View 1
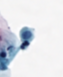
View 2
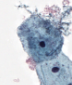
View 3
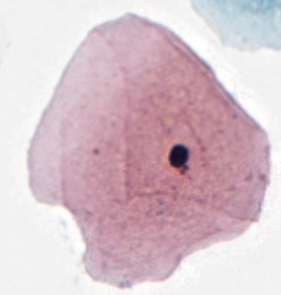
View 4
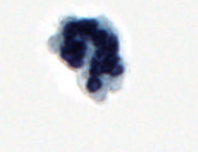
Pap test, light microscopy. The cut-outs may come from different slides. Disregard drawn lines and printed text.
View 1: squamous metaplasia
View 2: Gardnerella vaginalis (shift in flora suggestive of bacterial vaginosis)
View 3: superficial squamous cell(s)
View 4: polymorphonuclear neutrophil(s)